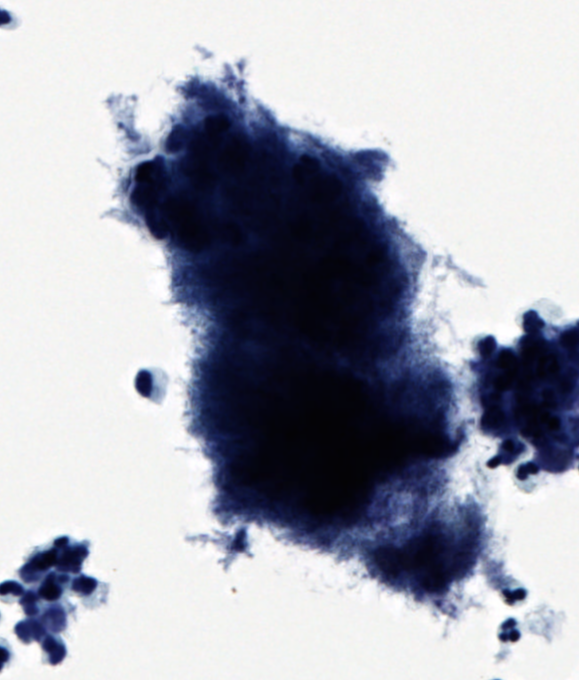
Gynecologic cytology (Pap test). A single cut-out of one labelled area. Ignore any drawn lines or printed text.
Read as bacteria morphologically consistent with Actinomyces spp.